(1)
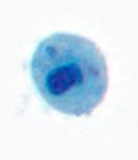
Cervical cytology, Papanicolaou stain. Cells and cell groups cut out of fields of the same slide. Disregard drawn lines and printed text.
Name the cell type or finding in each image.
Interpretation: squamous metaplasia.
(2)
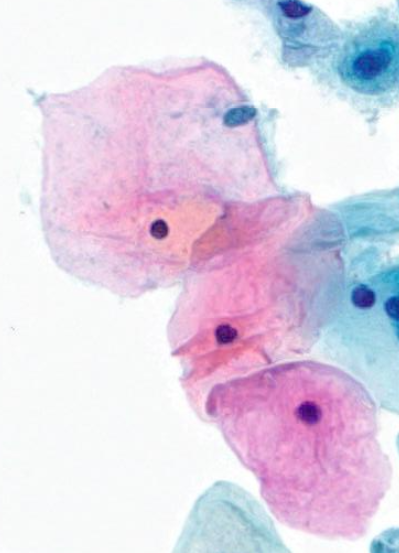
The finding here is superficial squamous cell(s).
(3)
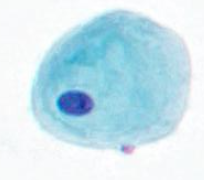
Intermediate squamous cell(s).
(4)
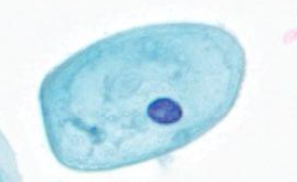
Interpretation: intermediate squamous cell(s).
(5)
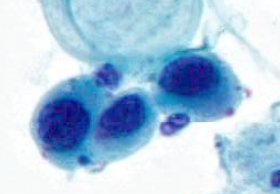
Interpretation: HSIL.